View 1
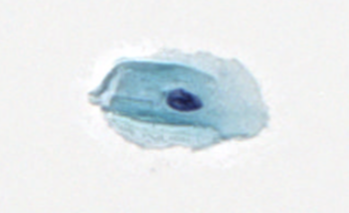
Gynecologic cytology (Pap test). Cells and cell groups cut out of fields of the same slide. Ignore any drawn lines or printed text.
Intermediate squamous cell(s).
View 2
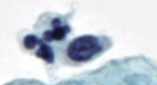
Interpretation: endocervical cell(s).
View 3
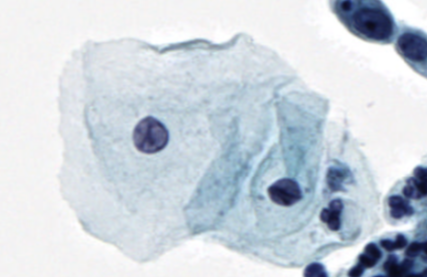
Interpretation: intermediate squamous cell(s).
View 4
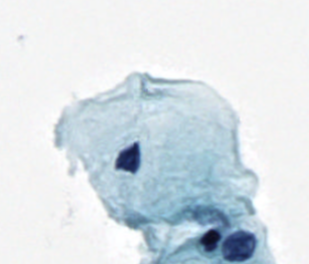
The finding here is superficial squamous cell(s).
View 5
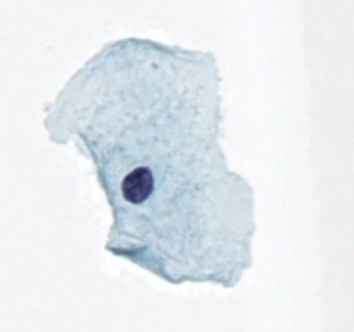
Seen here: intermediate squamous cell(s) (category: normal cellular component).
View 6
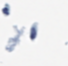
Read as endocervical cell(s).
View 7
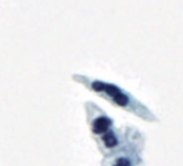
Interpretation: endocervical cell(s).
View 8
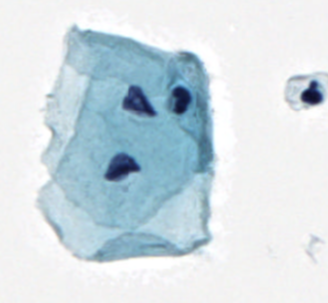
Superficial squamous cell(s).